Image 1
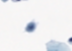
Papanicolaou-stained cervical cytology.
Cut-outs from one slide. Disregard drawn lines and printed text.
Finding: Trichomonas vaginalis
Category: organism
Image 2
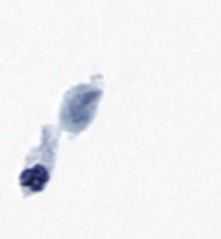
Finding: Trichomonas vaginalis
Category: organism
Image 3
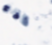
Finding: Trichomonas vaginalis
Category: organism
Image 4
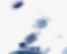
Finding: Trichomonas vaginalis
Category: organism
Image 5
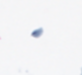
Finding: Trichomonas vaginalis
Category: organism